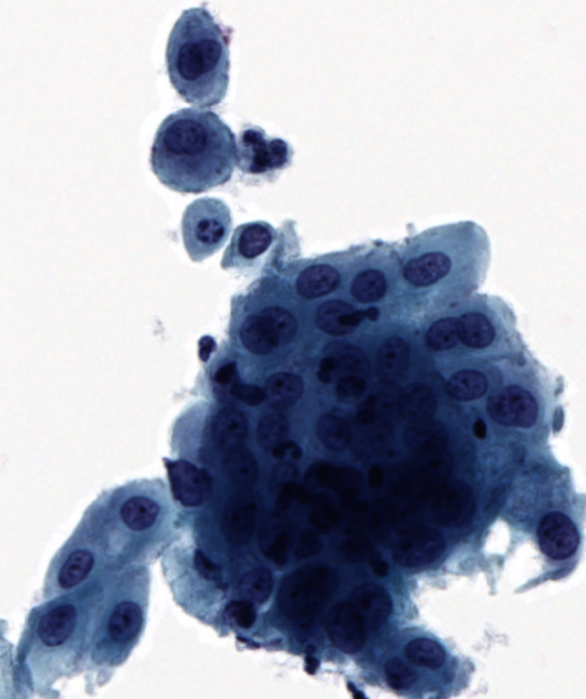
Gynecologic cytology (Pap test).
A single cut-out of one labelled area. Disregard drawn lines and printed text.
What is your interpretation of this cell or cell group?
Parabasal cell(s). Category: normal cellular component.